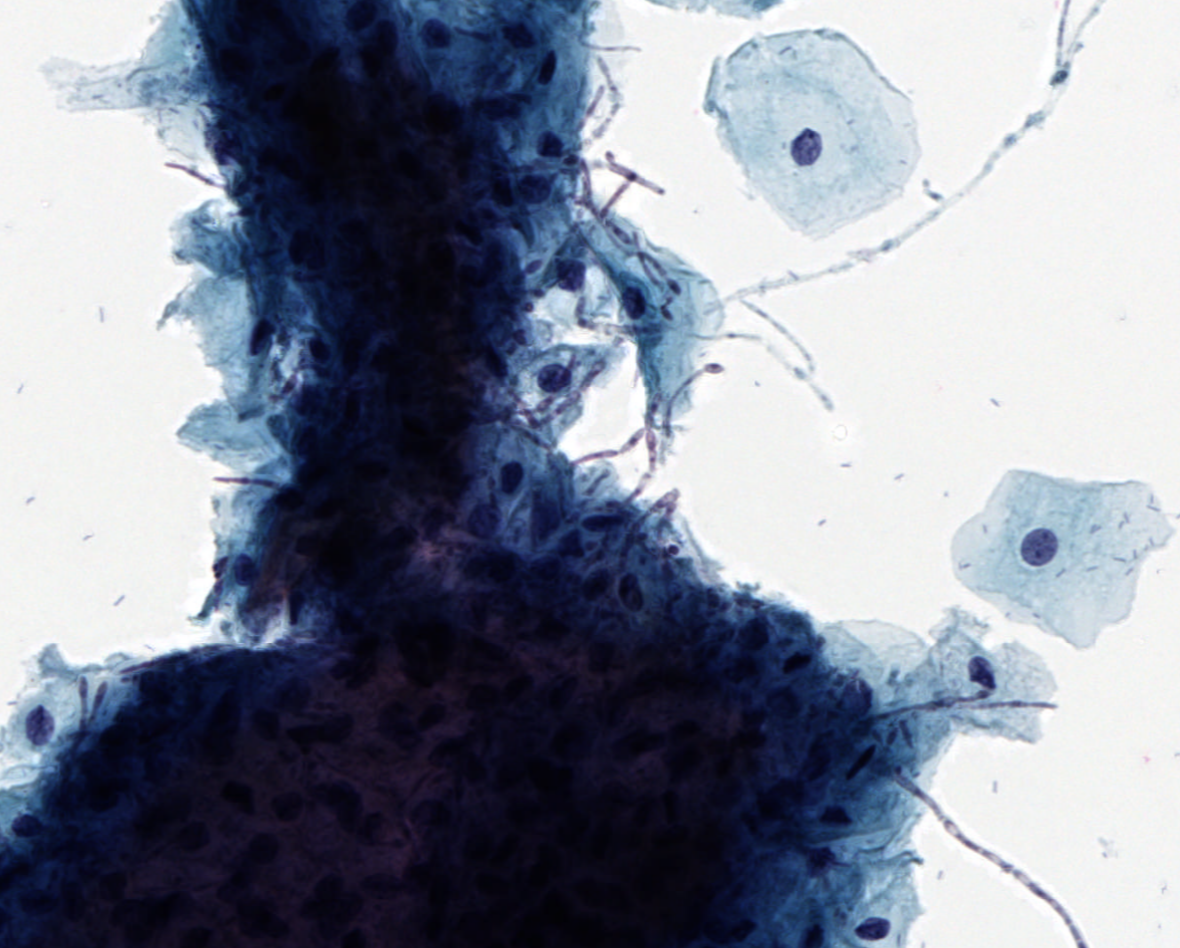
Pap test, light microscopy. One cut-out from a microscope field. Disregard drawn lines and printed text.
Read as Candida spp.